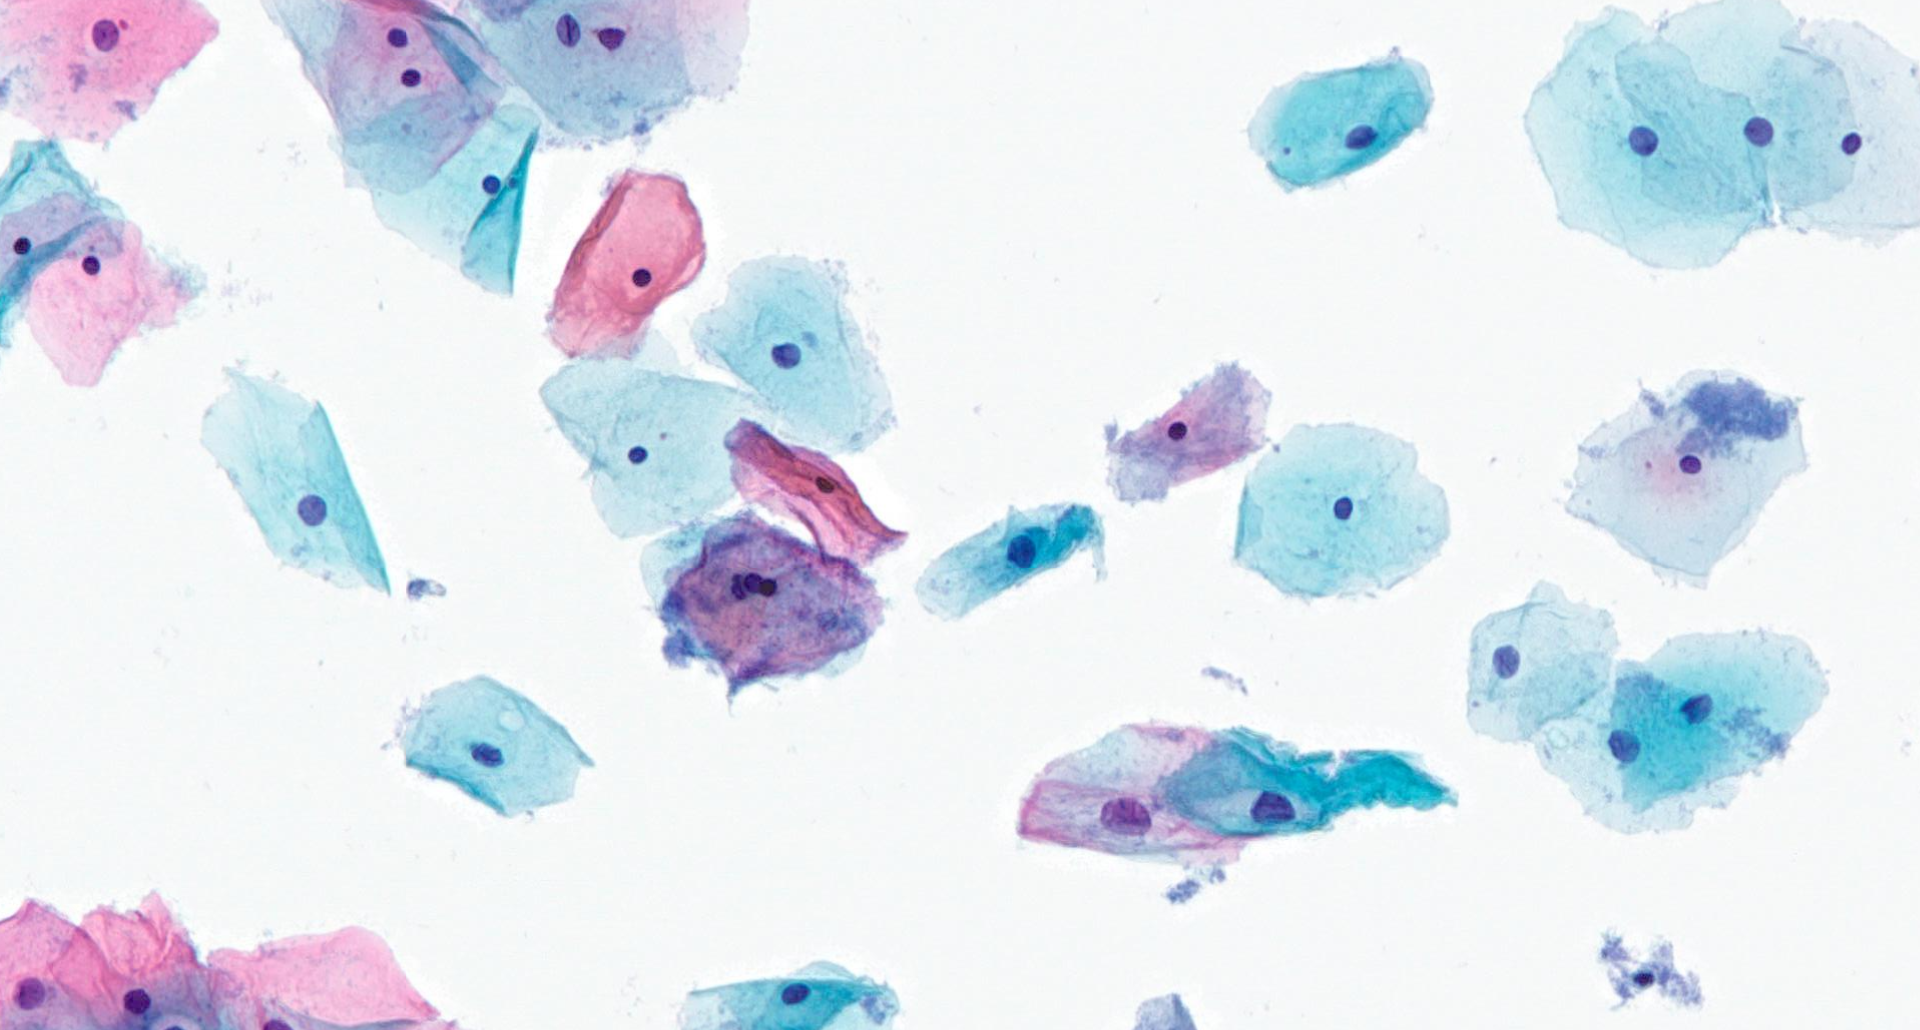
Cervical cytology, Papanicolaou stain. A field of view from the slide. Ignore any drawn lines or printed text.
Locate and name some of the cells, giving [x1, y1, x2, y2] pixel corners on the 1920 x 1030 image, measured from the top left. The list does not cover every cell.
1. Superficial squamous cell(s): [0, 155, 214, 399]
2. Intermediate squamous cell(s): [174, 363, 431, 647]
3. Superficial squamous cell(s): [298, 76, 751, 367]
4. Intermediate squamous cell(s): [356, 645, 618, 846]
5. Superficial squamous cell(s): [535, 322, 938, 703]
6. ASC-US: [990, 661, 1460, 922]
7. Superficial squamous cell(s): [1069, 309, 1466, 642]
8. Intermediate squamous cell(s): [1182, 6, 1451, 214]
9. Superficial squamous cell(s): [1505, 304, 1841, 631]
10. Intermediate squamous cell(s): [1518, 0, 1913, 279]